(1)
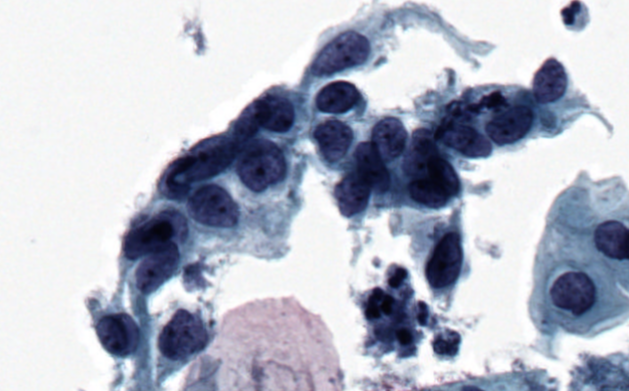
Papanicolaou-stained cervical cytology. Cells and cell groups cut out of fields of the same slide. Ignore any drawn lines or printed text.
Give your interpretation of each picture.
Interpretation: endocervical glandular cell(s).
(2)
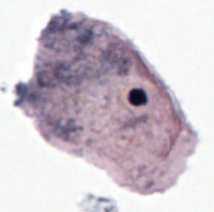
Read as superficial squamous cell(s).
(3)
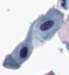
Squamous cell(s) with repair.
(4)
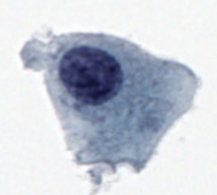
Interpretation: ASC-H.
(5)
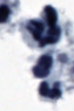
Read as polymorphonuclear neutrophil(s).